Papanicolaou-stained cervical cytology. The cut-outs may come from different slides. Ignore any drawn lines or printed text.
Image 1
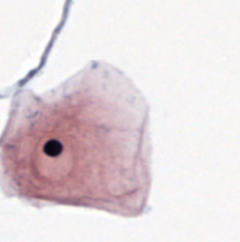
{"finding": "superficial squamous cell(s)", "category": "normal cellular component"}
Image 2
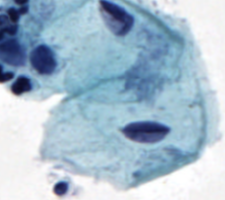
{"finding": "superficial squamous cell(s)", "category": "normal cellular component"}
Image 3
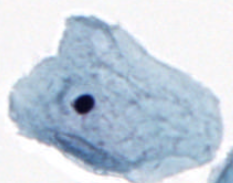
{"finding": "superficial squamous cell(s)", "category": "normal cellular component"}